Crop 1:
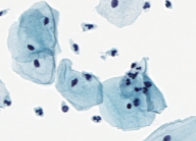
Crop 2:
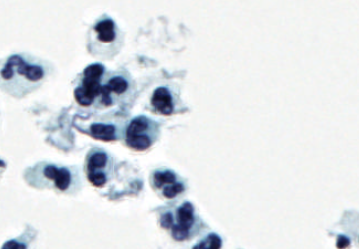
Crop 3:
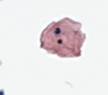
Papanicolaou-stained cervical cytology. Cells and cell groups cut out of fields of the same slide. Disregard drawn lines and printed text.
Crop 1: intermediate squamous cell(s)
Crop 2: neutrophil(s)
Crop 3: superficial squamous cell(s)